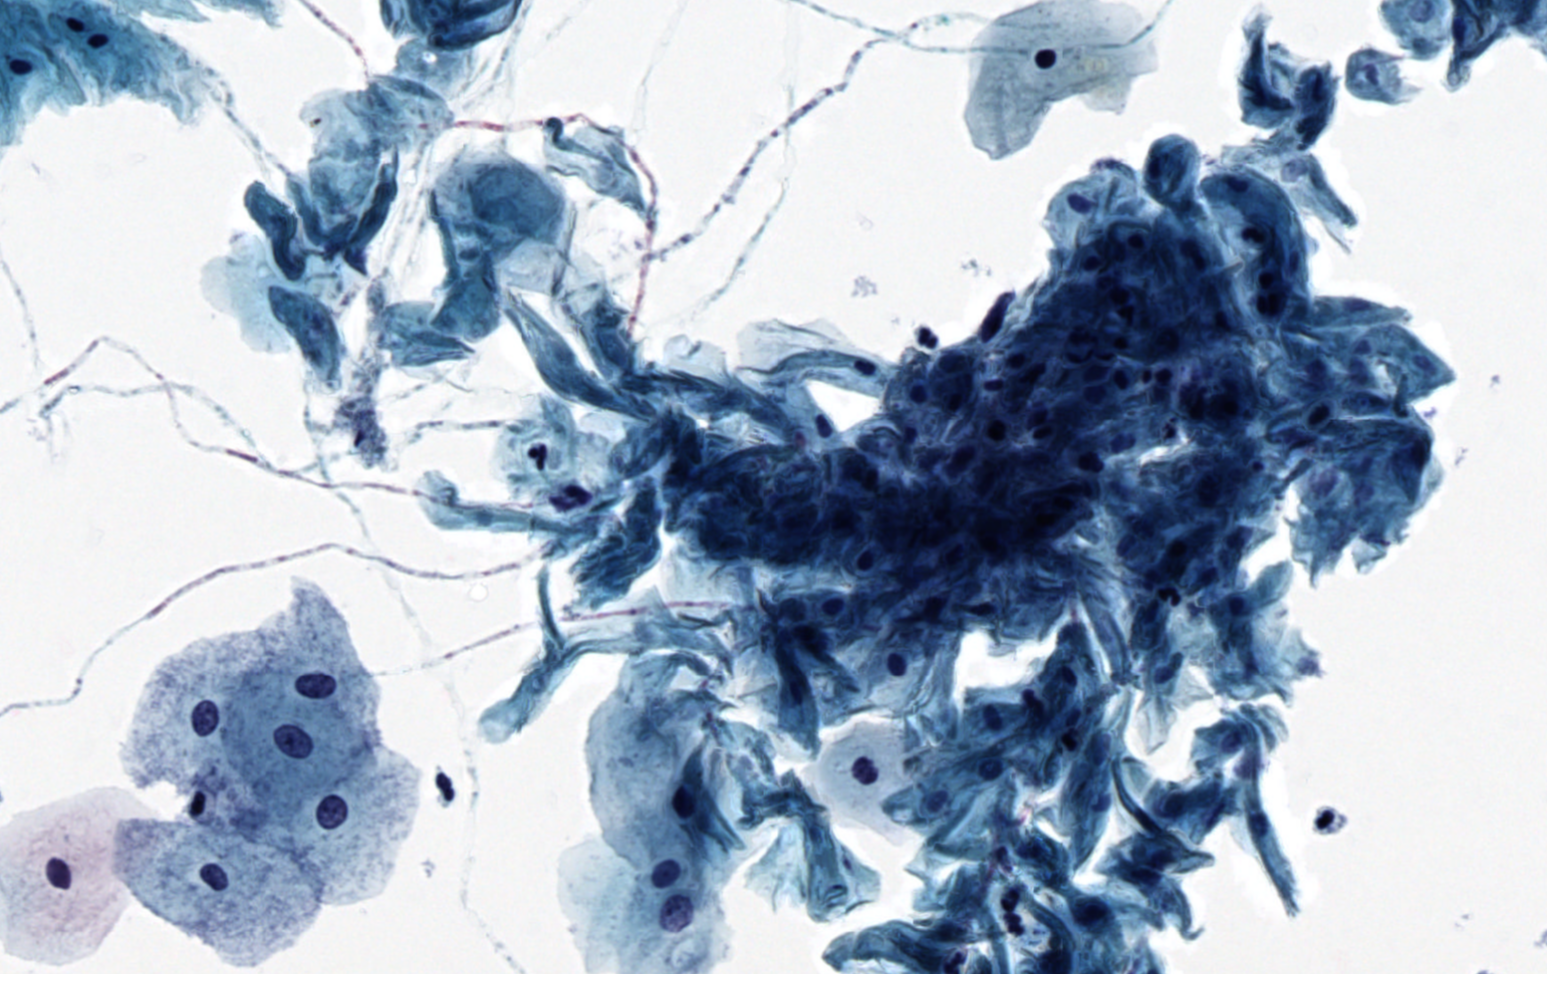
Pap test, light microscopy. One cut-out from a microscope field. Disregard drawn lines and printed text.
Finding: Candida spp.
Category: organism